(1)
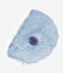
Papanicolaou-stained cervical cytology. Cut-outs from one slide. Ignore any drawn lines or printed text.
Finding: intermediate squamous cell(s)
Category: normal cellular component
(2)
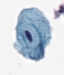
Finding: intermediate squamous cell(s)
Category: normal cellular component
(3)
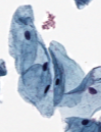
Finding: intermediate squamous cell(s)
Category: normal cellular component
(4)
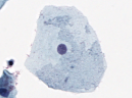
Finding: intermediate squamous cell(s)
Category: normal cellular component